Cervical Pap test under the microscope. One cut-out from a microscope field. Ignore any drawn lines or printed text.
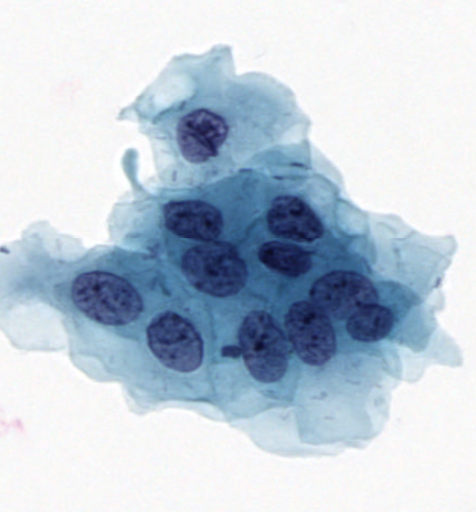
Interpretation: LSIL.